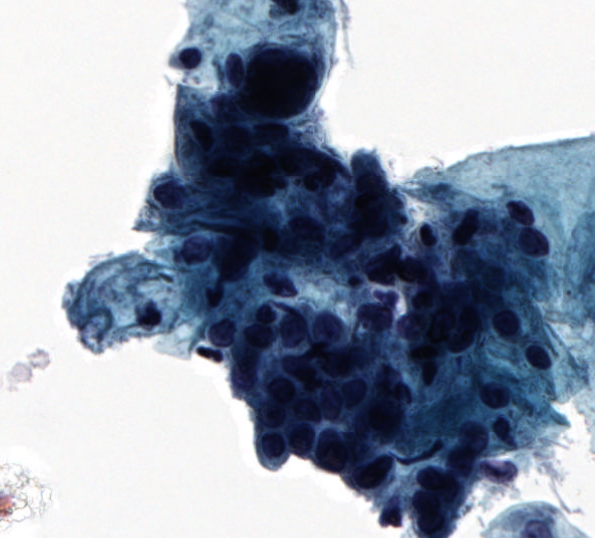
Cervical Pap test under the microscope.
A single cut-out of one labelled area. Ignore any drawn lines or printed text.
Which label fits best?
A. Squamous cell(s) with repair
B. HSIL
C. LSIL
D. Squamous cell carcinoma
B. HSIL